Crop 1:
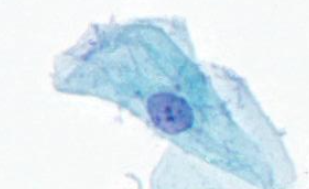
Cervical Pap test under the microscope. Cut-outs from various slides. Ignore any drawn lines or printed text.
Interpretation: intermediate squamous cell(s).
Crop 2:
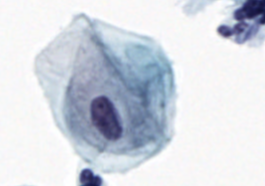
Intermediate squamous cell(s).
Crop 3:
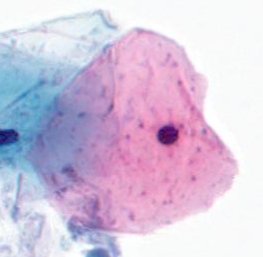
Superficial squamous cell(s).
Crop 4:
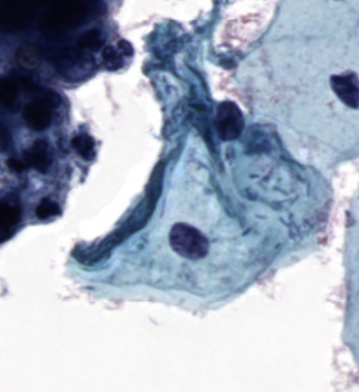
Interpretation: intermediate squamous cell(s).
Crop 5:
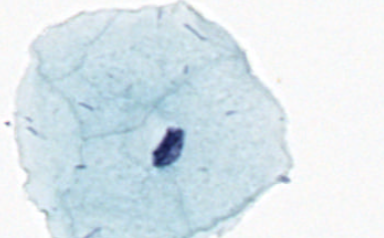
The finding here is superficial squamous cell(s).